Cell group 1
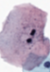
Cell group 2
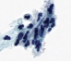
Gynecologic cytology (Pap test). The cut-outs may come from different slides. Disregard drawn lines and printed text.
Cell group 1: superficial squamous cell(s)
Cell group 2: neutrophil(s)